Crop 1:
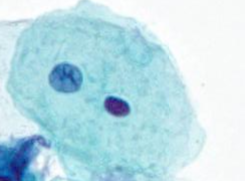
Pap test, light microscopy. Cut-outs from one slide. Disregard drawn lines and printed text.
This shows atypical squamous cells of undetermined significance (ASC-US).
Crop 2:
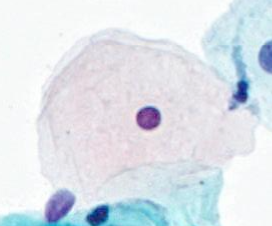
Interpretation: superficial squamous cell(s).
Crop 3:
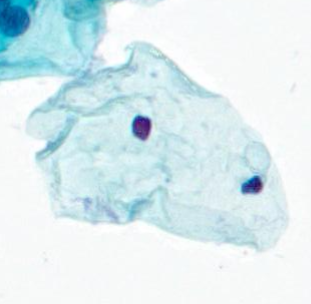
Seen here: superficial squamous cell(s) (category: normal cellular component).